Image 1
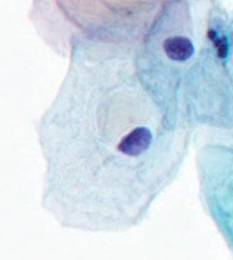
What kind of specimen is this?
Papanicolaou-stained cervical cytology.
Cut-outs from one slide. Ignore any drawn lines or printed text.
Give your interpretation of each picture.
This shows intermediate squamous cell(s).
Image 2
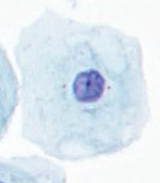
Intermediate squamous cell(s).
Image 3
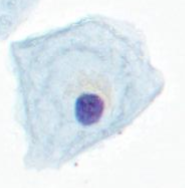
The finding here is intermediate squamous cell(s).
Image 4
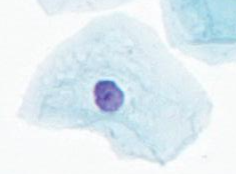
This shows intermediate squamous cell(s).
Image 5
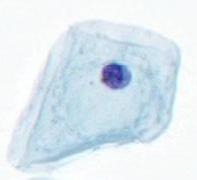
Interpretation: intermediate squamous cell(s).